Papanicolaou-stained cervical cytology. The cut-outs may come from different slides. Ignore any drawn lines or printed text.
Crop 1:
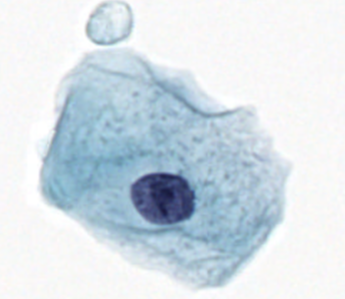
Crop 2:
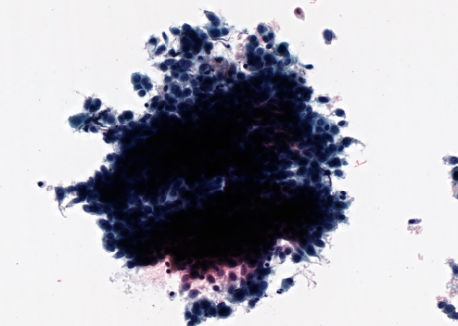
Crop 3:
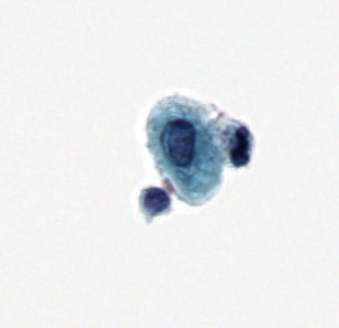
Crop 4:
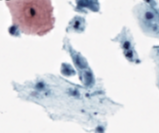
{"crop_1": "ASC-US", "crop_2": "ASC-H", "crop_3": "histiocyte(s)", "crop_4": "Trichomonas vaginalis"}